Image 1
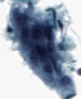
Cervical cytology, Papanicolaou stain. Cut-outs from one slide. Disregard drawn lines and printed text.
Finding: endocervical cell(s)
Category: normal cellular component
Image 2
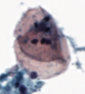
Finding: superficial squamous cell(s)
Category: normal cellular component
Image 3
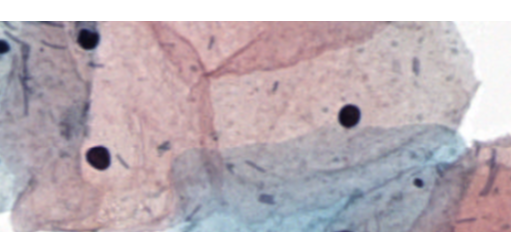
Finding: superficial squamous cell(s)
Category: normal cellular component